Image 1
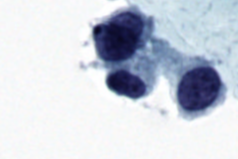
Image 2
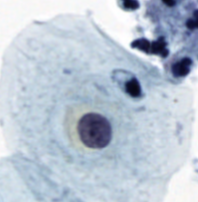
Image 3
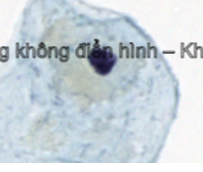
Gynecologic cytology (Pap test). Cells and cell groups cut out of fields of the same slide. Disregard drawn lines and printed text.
Image 1: HSIL
Image 2: intermediate squamous cell(s)
Image 3: superficial squamous cell(s)